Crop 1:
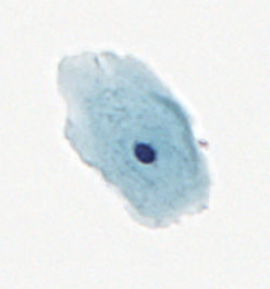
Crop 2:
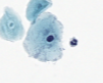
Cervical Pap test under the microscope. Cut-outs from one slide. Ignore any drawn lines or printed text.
Crop 1: superficial squamous cell(s)
Crop 2: superficial squamous cell(s)